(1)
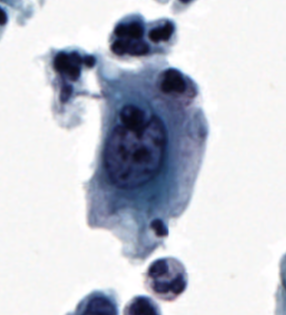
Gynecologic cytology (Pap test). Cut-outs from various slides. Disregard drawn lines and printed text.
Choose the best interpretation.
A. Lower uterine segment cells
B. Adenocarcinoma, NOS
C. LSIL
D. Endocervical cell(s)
C. LSIL
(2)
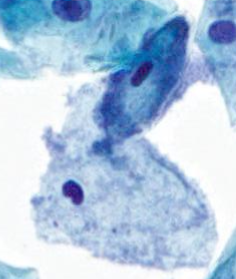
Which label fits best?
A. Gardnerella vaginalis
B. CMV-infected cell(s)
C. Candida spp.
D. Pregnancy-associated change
A. Gardnerella vaginalis